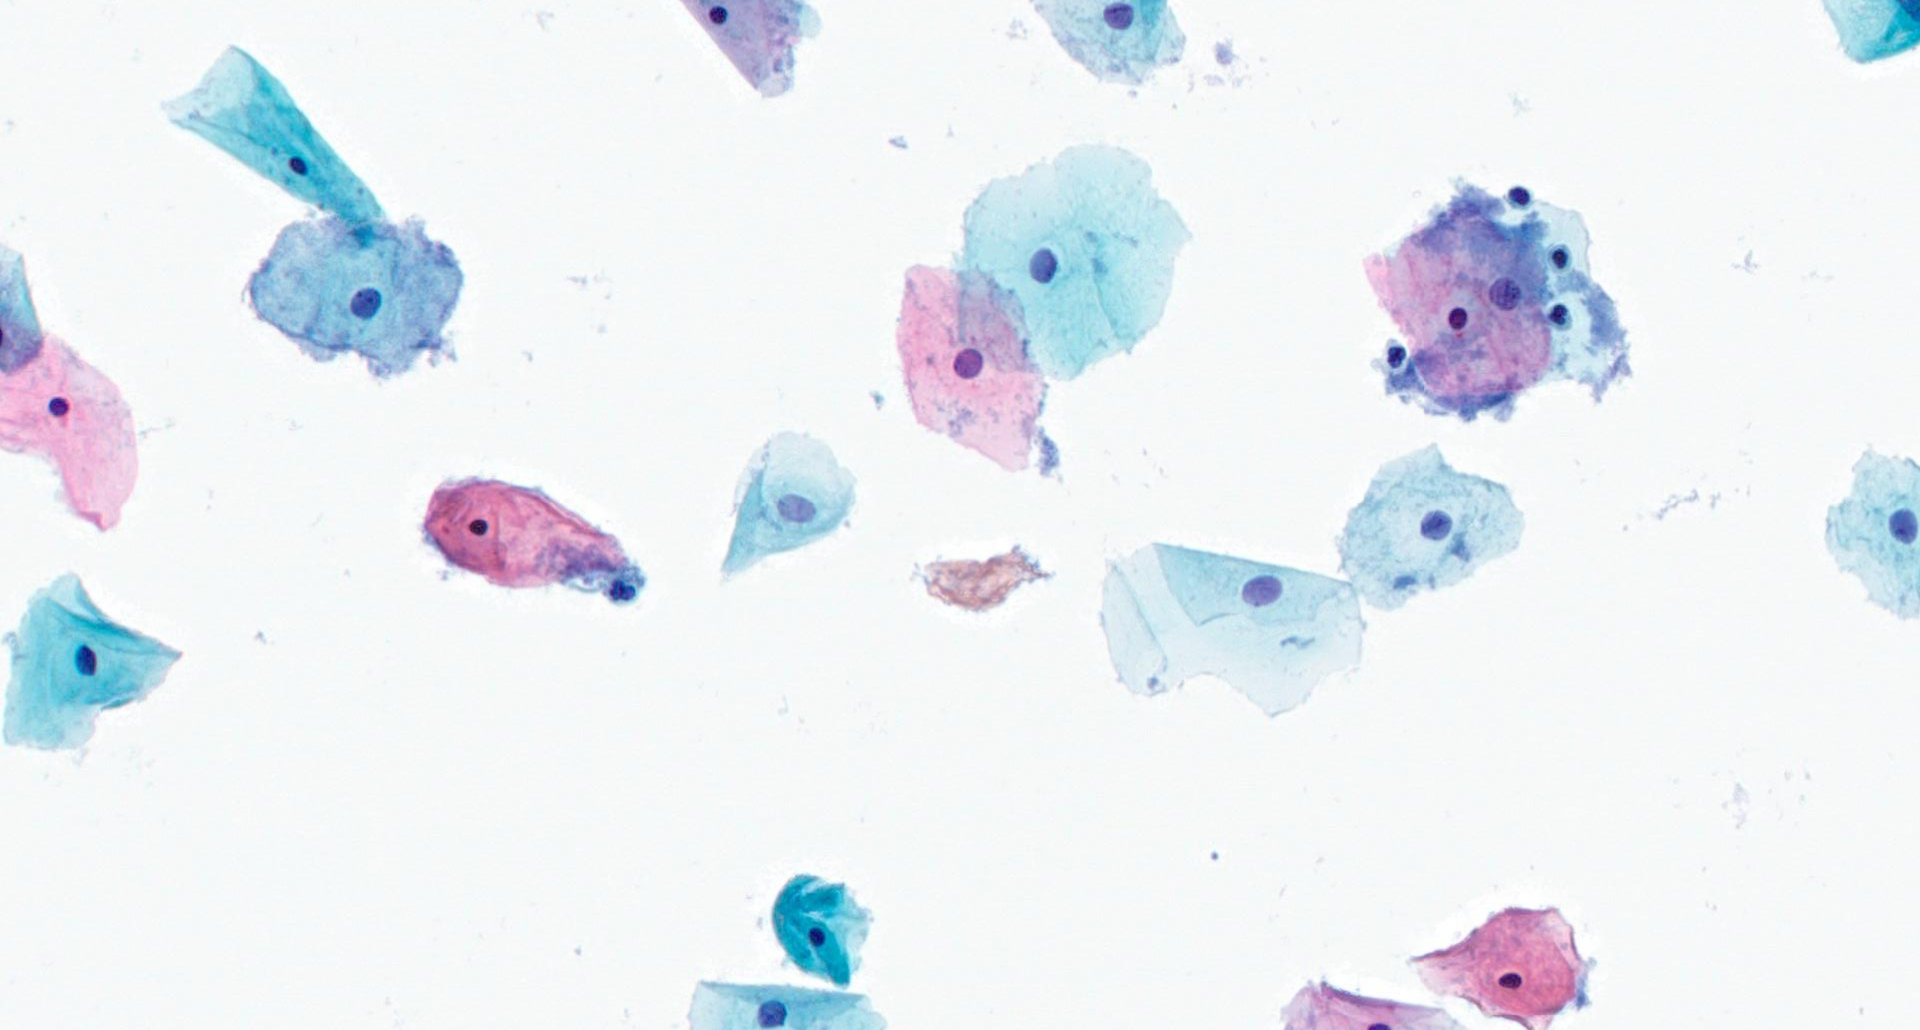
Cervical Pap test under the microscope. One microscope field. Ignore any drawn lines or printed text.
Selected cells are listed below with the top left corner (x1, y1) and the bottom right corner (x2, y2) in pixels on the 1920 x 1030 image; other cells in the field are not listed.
- x1=7, y1=568, x2=189, y2=760: superficial squamous cell(s)
- x1=219, y1=198, x2=478, y2=390: Gardnerella vaginalis
- x1=404, y1=462, x2=650, y2=645: superficial squamous cell(s)
- x1=681, y1=410, x2=877, y2=597: intermediate squamous cell(s)
- x1=742, y1=850, x2=893, y2=997: superficial squamous cell(s)
- x1=841, y1=137, x2=1200, y2=494: superficial squamous cell(s)
- x1=1087, y1=433, x2=1541, y2=739: intermediate squamous cell(s)
- x1=1392, y1=879, x2=1627, y2=1030: superficial squamous cell(s)